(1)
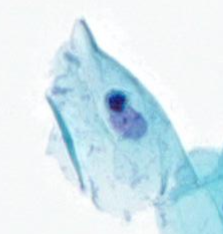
Papanicolaou-stained cervical cytology.
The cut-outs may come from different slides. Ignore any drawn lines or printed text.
Read as intermediate squamous cell(s).
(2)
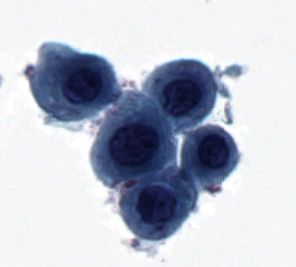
This shows parabasal cell(s).
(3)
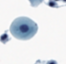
Interpretation: parabasal cell(s).
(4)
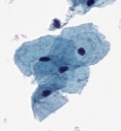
Intermediate squamous cell(s). Category: normal cellular component.